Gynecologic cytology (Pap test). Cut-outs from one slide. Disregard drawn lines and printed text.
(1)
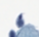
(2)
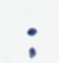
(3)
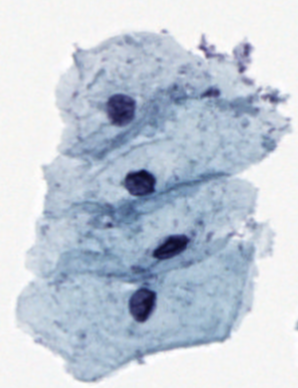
Image 1: Trichomonas vaginalis
Image 2: Trichomonas vaginalis
Image 3: intermediate squamous cell(s)